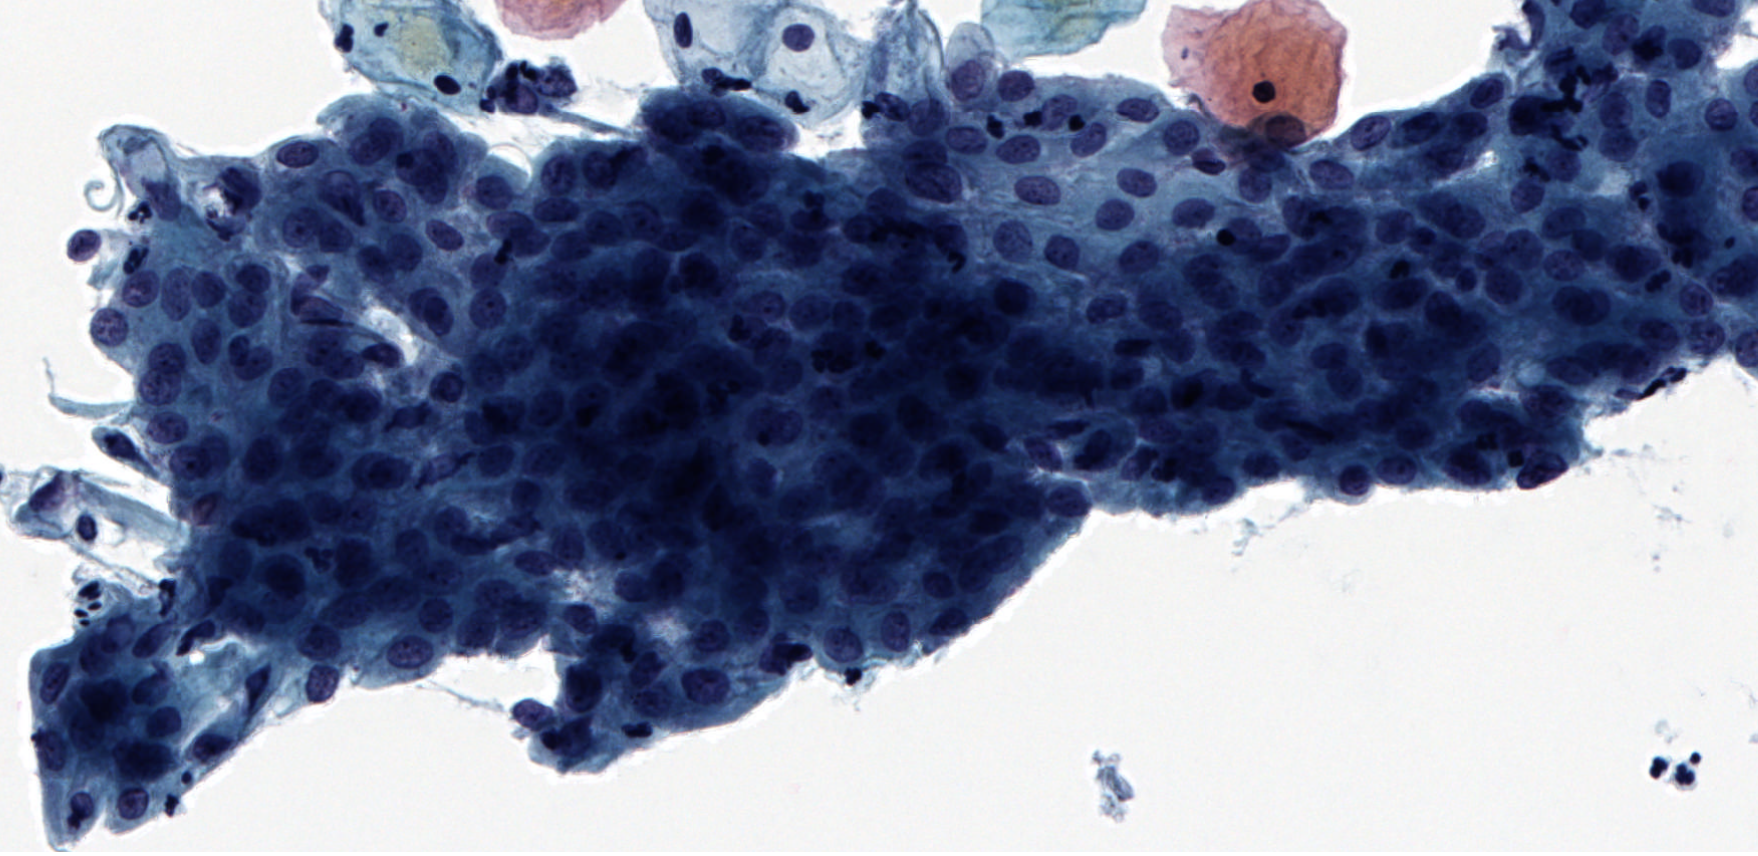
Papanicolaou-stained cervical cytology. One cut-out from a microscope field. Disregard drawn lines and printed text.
Finding: atypical squamous cells, cannot exclude HSIL (ASC-H)
Category: epithelial cell abnormality, squamous